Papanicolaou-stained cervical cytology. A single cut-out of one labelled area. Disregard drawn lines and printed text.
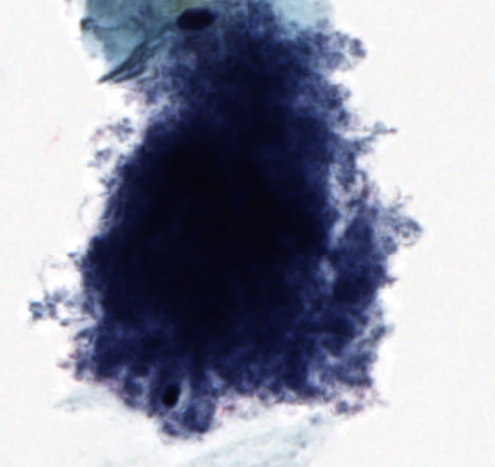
Interpretation: bacteria morphologically consistent with Actinomyces spp.